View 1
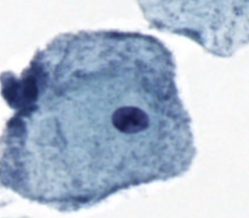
Gynecologic cytology (Pap test).
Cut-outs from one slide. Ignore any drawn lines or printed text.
Intermediate squamous cell(s).
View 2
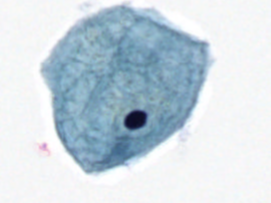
This shows superficial squamous cell(s).
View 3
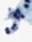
Read as neutrophil(s).
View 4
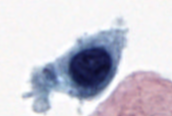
Read as squamous metaplasia.
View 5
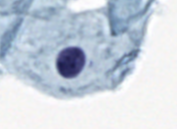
This shows intermediate squamous cell(s).
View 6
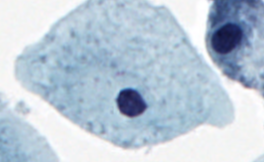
This shows superficial squamous cell(s).